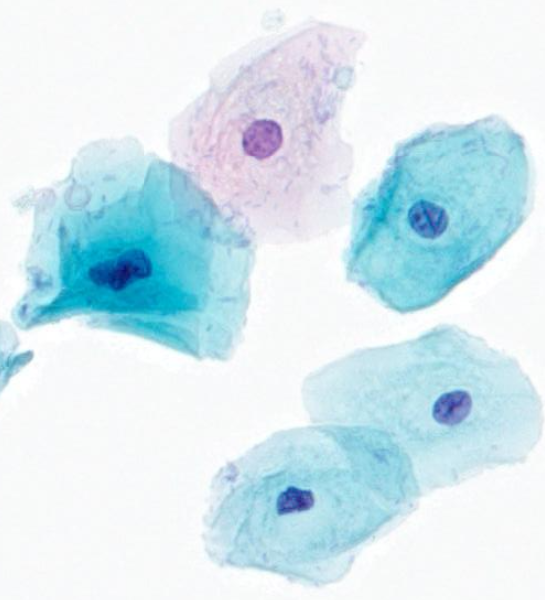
Pap test, light microscopy.
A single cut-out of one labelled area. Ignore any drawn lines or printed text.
Seen here: intermediate squamous cell(s) (category: normal cellular component).